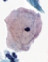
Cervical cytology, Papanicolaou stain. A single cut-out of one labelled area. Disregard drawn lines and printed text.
{"finding": "superficial squamous cell(s)", "category": "normal cellular component"}